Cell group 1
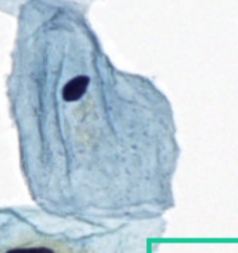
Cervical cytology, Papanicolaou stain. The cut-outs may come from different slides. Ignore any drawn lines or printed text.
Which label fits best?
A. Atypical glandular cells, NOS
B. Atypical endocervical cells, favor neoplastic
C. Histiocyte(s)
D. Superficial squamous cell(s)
D. Superficial squamous cell(s)
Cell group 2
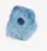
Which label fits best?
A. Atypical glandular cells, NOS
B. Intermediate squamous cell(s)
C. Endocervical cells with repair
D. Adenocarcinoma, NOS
B. Intermediate squamous cell(s)